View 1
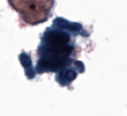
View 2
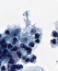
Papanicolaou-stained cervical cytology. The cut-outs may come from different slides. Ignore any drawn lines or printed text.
View 1: cell(s) infected with herpes simplex virus (HSV)
View 2: Trichomonas vaginalis